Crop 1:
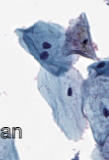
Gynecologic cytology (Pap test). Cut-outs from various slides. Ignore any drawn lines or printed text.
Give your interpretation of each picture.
This shows intermediate squamous cell(s).
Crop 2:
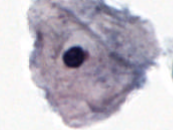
Superficial squamous cell(s).
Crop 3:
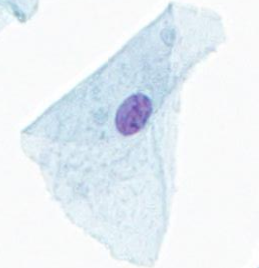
This shows intermediate squamous cell(s).
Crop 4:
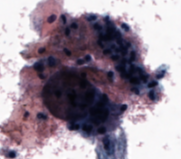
The finding here is shift in flora suggestive of bacterial vaginosis.
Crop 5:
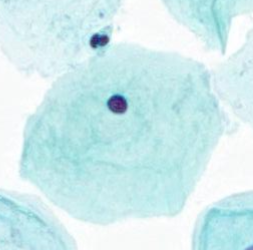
Superficial squamous cell(s). Category: normal cellular component.